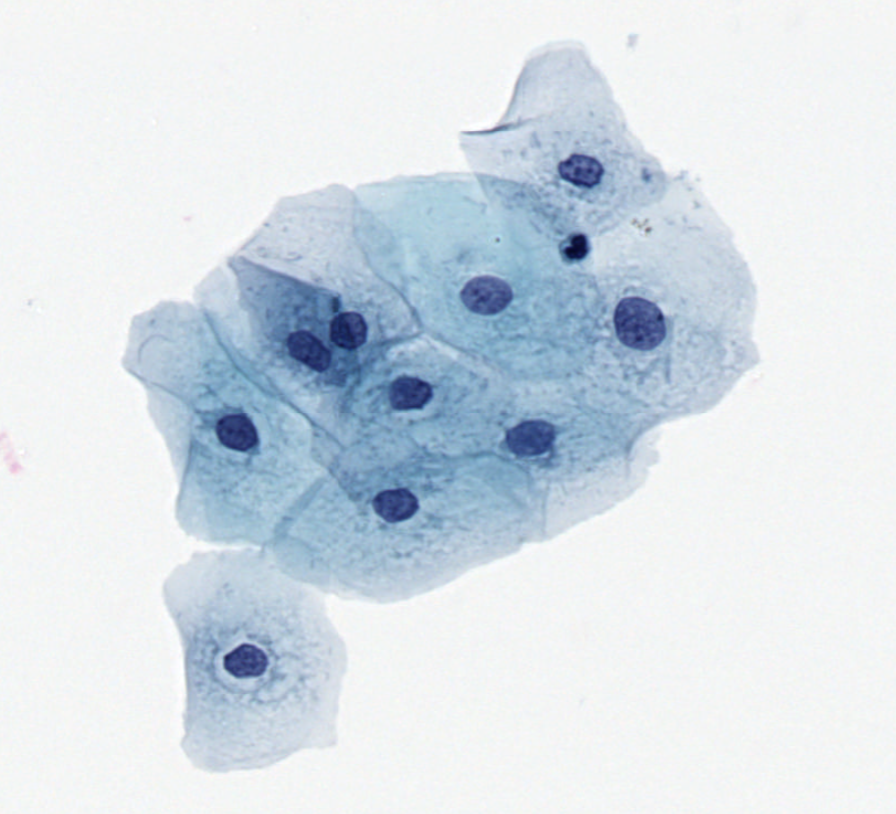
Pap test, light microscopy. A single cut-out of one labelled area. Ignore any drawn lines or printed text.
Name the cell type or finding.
This shows intermediate squamous cell(s).